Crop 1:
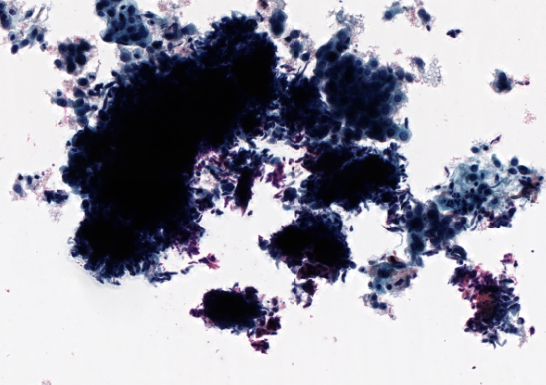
Cervical cytology, Papanicolaou stain.
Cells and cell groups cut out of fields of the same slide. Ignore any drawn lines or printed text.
The finding here is squamous cell carcinoma (SCC).
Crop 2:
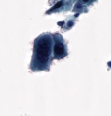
Read as high-grade squamous intraepithelial lesion (HSIL).
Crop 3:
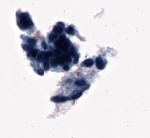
Read as ASC-H.
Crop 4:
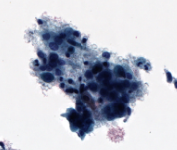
Read as squamous cell carcinoma (SCC).
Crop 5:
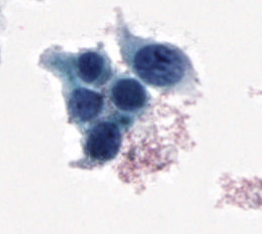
Low-grade squamous intraepithelial lesion (LSIL).
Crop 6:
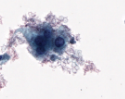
Interpretation: squamous cell carcinoma (SCC).